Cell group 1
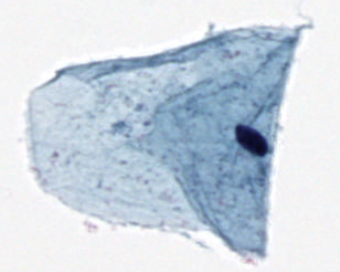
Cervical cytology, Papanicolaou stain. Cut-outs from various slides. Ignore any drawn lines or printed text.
Finding: intermediate squamous cell(s)
Category: normal cellular component
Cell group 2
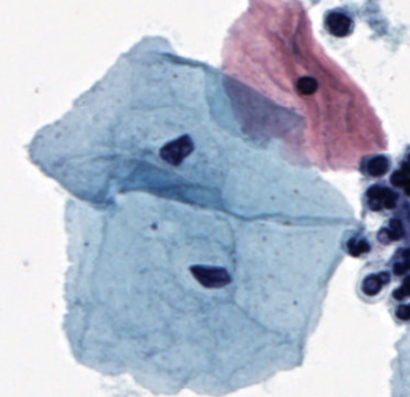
Finding: superficial squamous cell(s)
Category: normal cellular component
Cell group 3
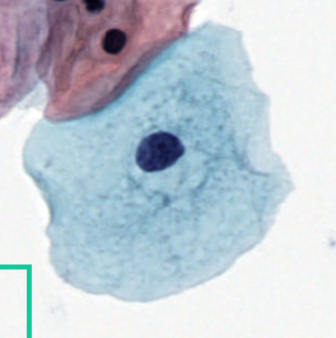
Finding: intermediate squamous cell(s)
Category: normal cellular component